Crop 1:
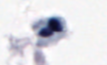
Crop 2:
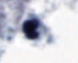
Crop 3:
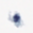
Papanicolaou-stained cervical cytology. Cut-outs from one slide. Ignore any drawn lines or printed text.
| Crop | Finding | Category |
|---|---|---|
| 1 | neutrophil(s) | - |
| 2 | neutrophil(s) | - |
| 3 | neutrophil(s) | - |